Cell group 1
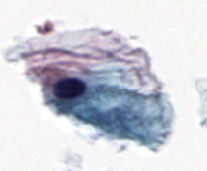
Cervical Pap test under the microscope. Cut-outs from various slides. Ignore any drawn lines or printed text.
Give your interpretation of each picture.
Superficial squamous cell(s). Category: normal cellular component.
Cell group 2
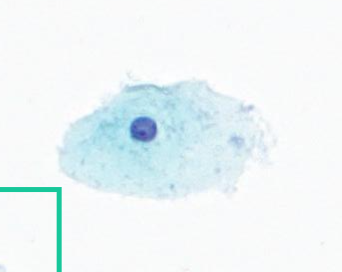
This shows superficial squamous cell(s).
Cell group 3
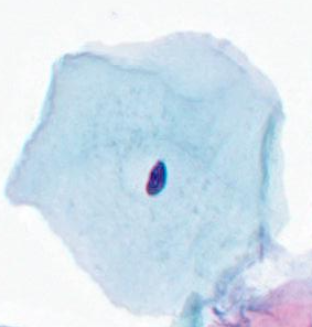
Seen here: superficial squamous cell(s) (category: normal cellular component).
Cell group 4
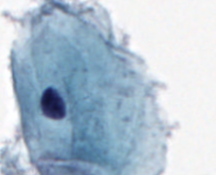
Seen here: intermediate squamous cell(s) (category: normal cellular component).
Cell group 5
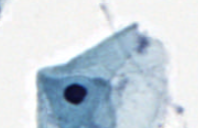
Interpretation: intermediate squamous cell(s).